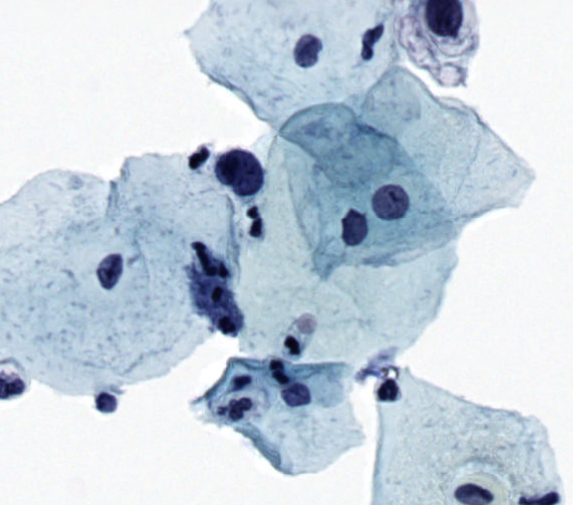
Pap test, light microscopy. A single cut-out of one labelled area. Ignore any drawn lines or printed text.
Finding: intermediate squamous cell(s)
Category: normal cellular component